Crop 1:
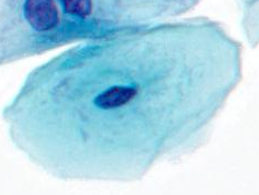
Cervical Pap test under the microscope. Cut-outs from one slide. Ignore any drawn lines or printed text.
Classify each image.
Interpretation: superficial squamous cell(s).
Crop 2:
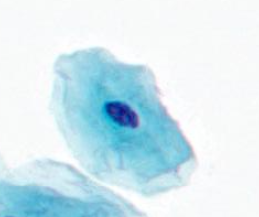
This shows superficial squamous cell(s).
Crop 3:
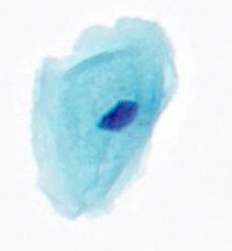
Read as superficial squamous cell(s).
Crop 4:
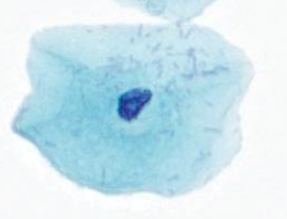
Read as superficial squamous cell(s).
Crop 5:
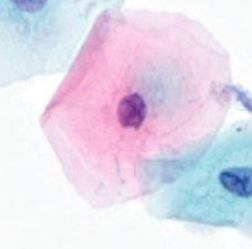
Superficial squamous cell(s).
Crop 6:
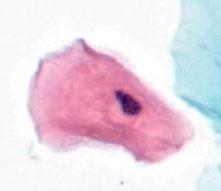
The finding here is superficial squamous cell(s).